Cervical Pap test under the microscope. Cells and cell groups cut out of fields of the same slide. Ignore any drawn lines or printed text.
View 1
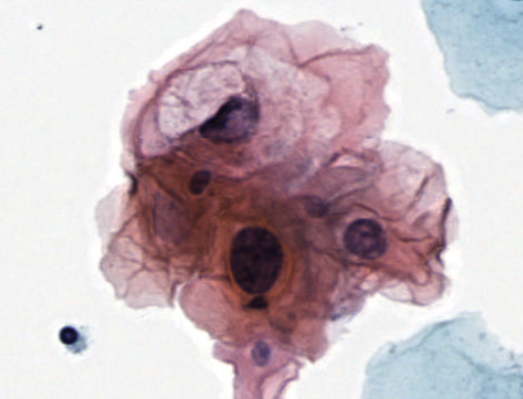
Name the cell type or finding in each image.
This shows atypical squamous cells of undetermined significance (ASC-US).
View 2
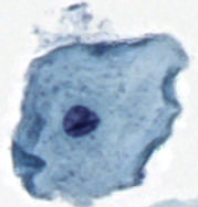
The finding here is intermediate squamous cell(s).
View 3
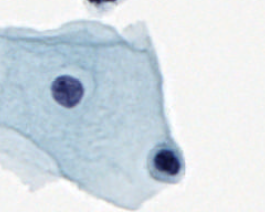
Interpretation: intermediate squamous cell(s).
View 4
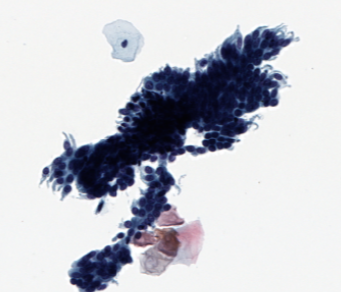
Interpretation: endocervical glandular cell(s).